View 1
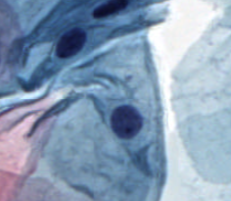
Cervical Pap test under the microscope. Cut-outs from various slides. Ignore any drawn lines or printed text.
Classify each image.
The finding here is intermediate squamous cell(s).
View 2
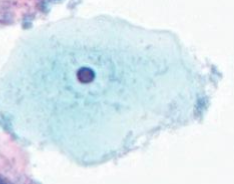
The finding here is superficial squamous cell(s).
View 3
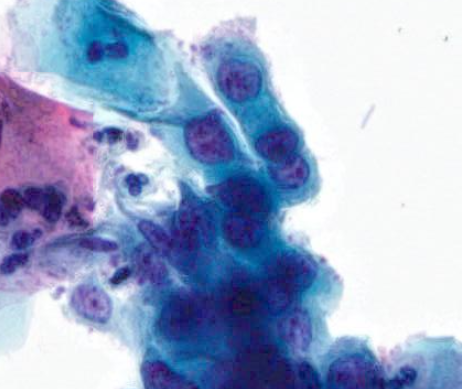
Read as atypical squamous cells, cannot exclude HSIL (ASC-H).
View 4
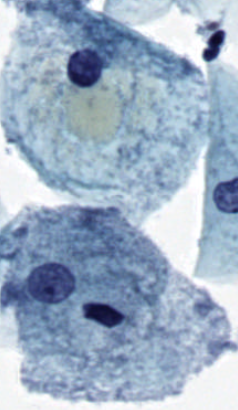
Gardnerella vaginalis. Category: organism.
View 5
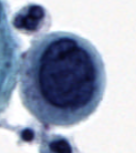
The finding here is atypical squamous cells, cannot exclude HSIL (ASC-H).
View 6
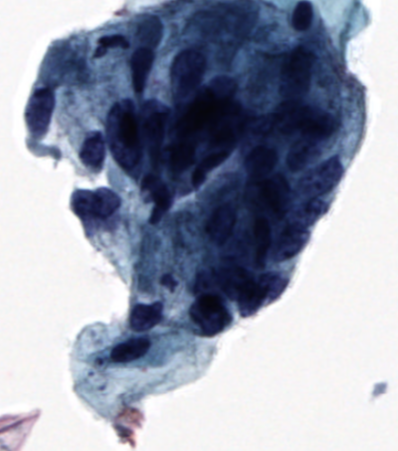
The finding here is endocervical glandular cell(s).
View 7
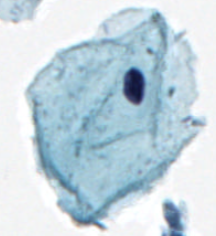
This shows intermediate squamous cell(s).
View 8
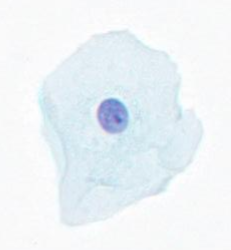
Intermediate squamous cell(s). Category: normal cellular component.